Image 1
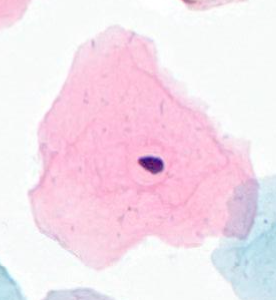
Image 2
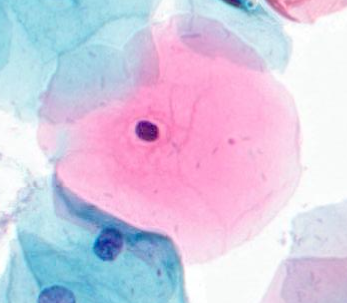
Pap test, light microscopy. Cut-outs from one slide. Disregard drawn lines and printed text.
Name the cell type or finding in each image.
Image 1: superficial squamous cell(s)
Image 2: superficial squamous cell(s)